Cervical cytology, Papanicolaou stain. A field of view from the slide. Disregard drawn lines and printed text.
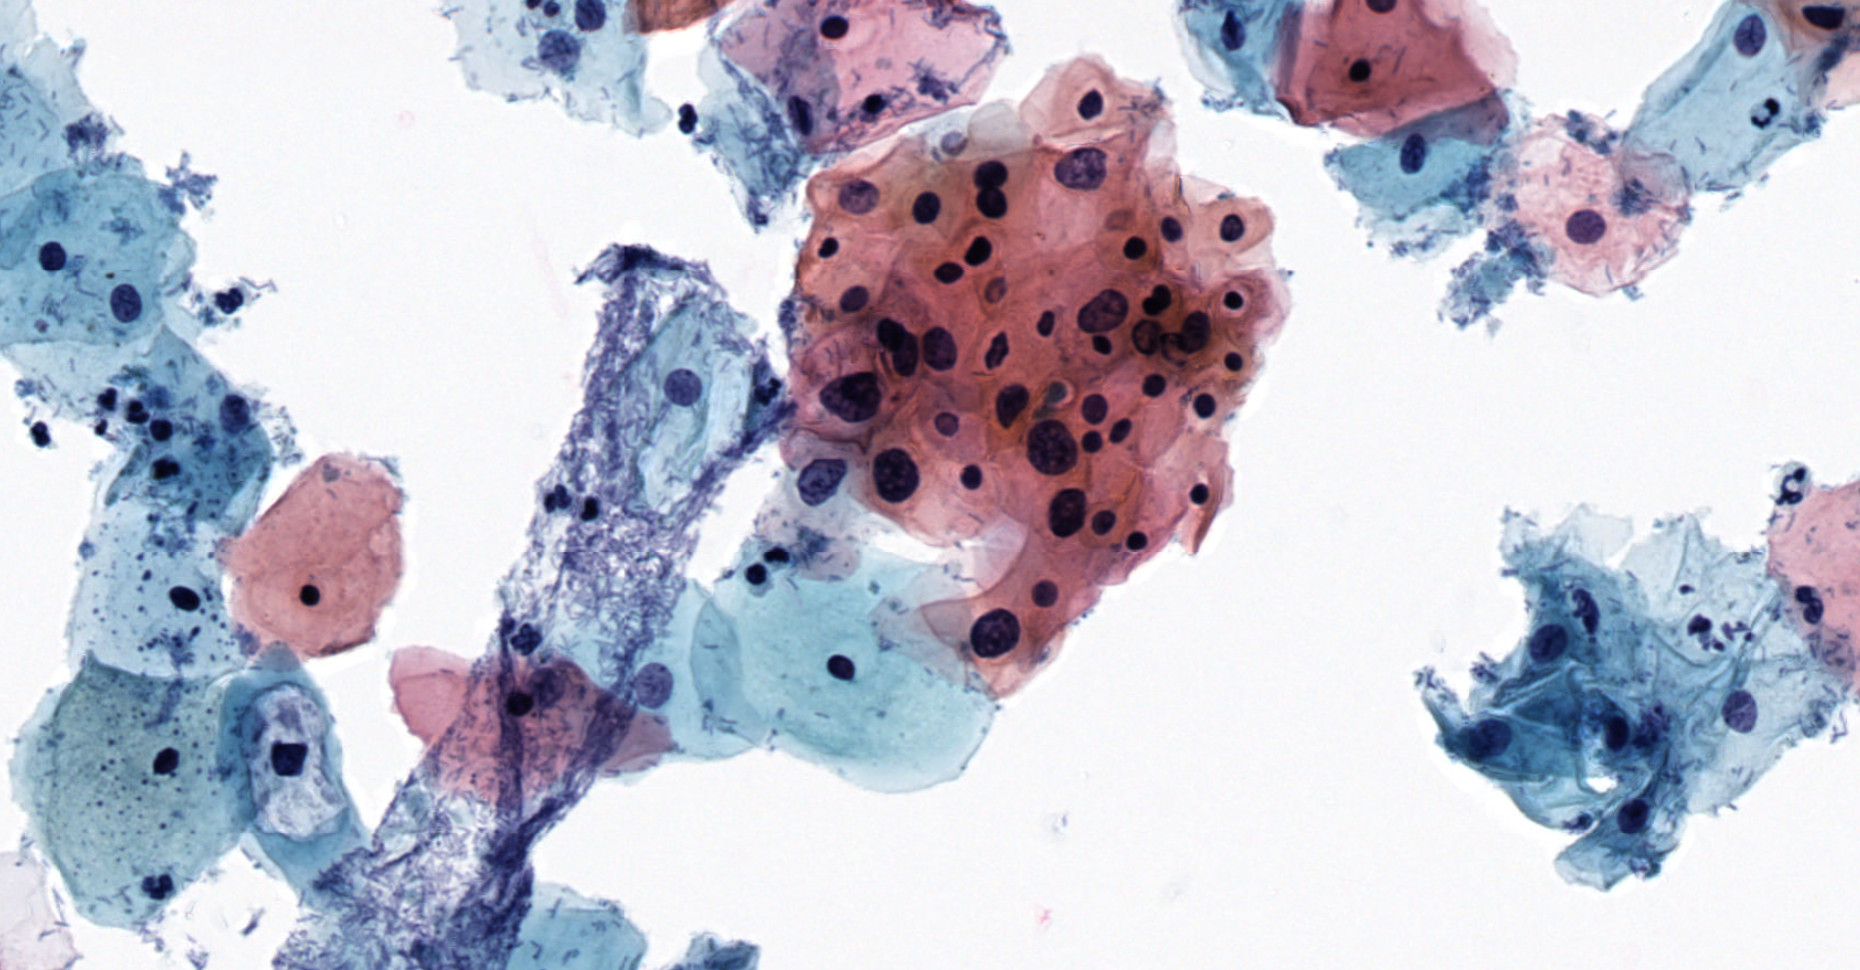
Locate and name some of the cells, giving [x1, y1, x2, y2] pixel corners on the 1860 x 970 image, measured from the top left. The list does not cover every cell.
- [649, 10, 1353, 786]: LSIL